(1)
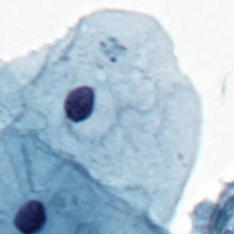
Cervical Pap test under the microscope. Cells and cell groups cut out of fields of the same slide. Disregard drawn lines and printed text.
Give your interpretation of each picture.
This shows intermediate squamous cell(s).
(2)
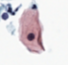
The finding here is superficial squamous cell(s).
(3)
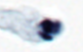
The finding here is neutrophil(s).
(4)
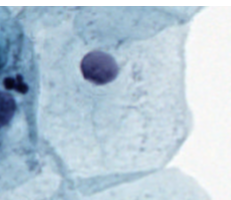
Interpretation: intermediate squamous cell(s).
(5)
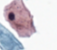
Superficial squamous cell(s).